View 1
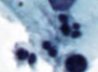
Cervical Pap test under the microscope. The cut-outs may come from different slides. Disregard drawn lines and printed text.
{"finding": "neutrophil(s)"}
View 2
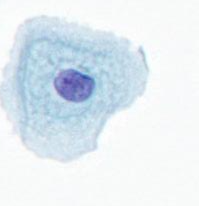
{"finding": "intermediate squamous cell(s)", "category": "normal cellular component"}
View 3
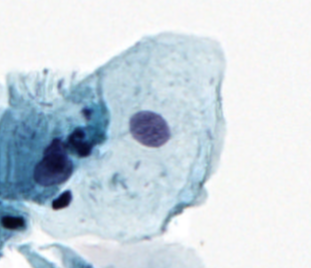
{"finding": "intermediate squamous cell(s)", "category": "normal cellular component"}
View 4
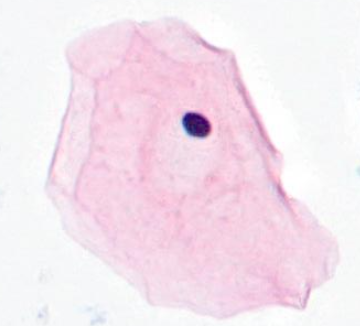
{"finding": "superficial squamous cell(s)", "category": "normal cellular component"}
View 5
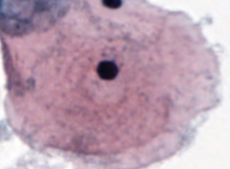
{"finding": "superficial squamous cell(s)", "category": "normal cellular component"}
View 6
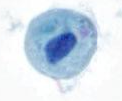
{"finding": "ASC-H", "category": "epithelial cell abnormality, squamous"}